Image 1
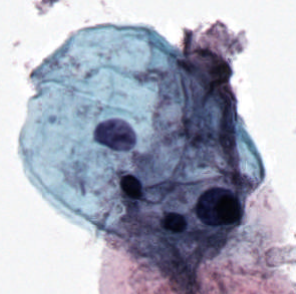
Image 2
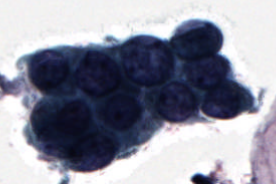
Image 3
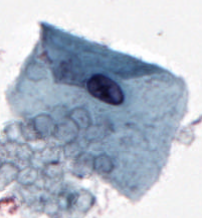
Cervical Pap test under the microscope.
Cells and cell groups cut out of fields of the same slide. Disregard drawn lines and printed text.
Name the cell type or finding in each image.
Image 1: intermediate squamous cell(s)
Image 2: endometrial cells
Image 3: intermediate squamous cell(s)